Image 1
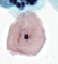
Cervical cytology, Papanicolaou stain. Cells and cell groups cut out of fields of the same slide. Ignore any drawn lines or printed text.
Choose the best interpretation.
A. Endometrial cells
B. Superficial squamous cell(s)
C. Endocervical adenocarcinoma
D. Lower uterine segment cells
B. Superficial squamous cell(s)
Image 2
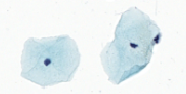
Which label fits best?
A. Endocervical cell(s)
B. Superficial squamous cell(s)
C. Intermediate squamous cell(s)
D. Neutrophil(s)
C. Intermediate squamous cell(s)